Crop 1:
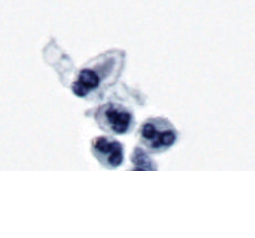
Pap test, light microscopy.
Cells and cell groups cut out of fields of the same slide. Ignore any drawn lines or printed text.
This shows polymorphonuclear neutrophil(s).
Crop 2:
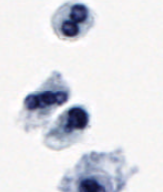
Read as polymorphonuclear neutrophil(s).
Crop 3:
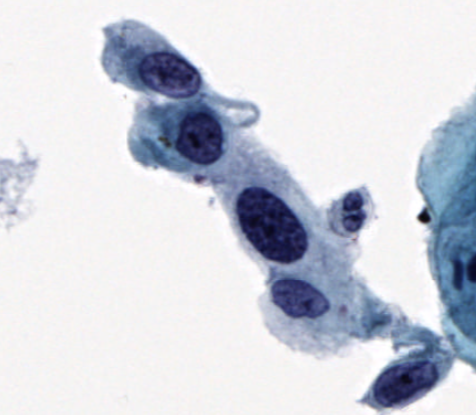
This shows atypical squamous cells, cannot exclude HSIL (ASC-H).
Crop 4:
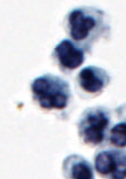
Polymorphonuclear neutrophil(s).
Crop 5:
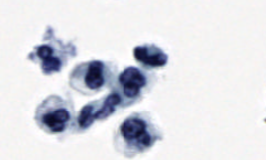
Read as polymorphonuclear neutrophil(s).